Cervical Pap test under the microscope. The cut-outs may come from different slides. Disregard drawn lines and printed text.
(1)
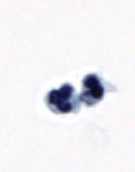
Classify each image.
Read as polymorphonuclear neutrophil(s).
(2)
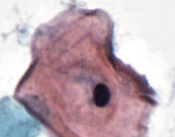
Seen here: superficial squamous cell(s) (category: normal cellular component).